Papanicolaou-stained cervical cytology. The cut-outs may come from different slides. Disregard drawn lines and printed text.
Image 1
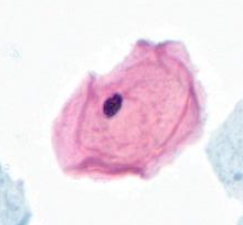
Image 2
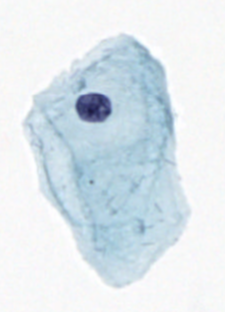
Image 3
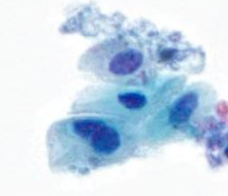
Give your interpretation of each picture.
Image 1: superficial squamous cell(s)
Image 2: intermediate squamous cell(s)
Image 3: squamous metaplasia